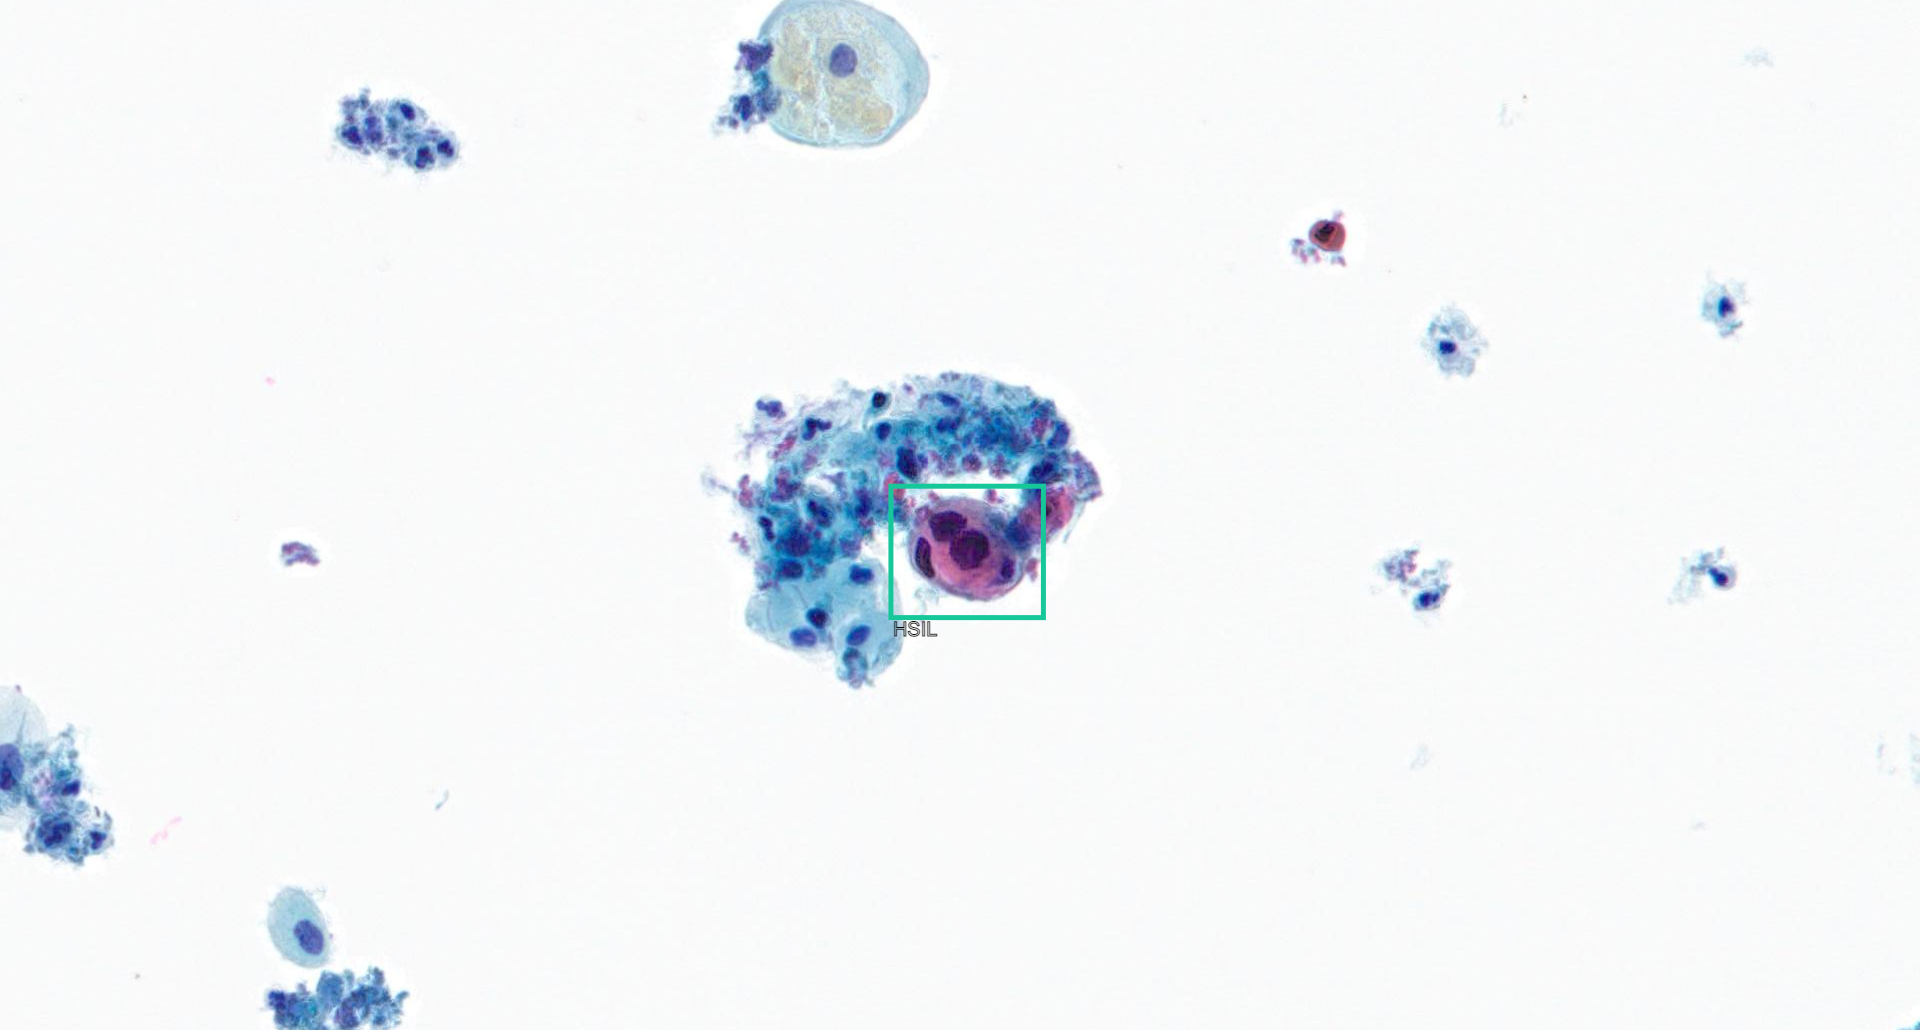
Cervical cytology, Papanicolaou stain.
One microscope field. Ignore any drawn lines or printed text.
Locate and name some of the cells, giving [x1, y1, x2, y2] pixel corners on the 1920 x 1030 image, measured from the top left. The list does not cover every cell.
Parabasal cell(s) at [245, 859, 377, 981]
High-grade squamous intraepithelial lesion (HSIL) at [891, 486, 1043, 618]